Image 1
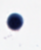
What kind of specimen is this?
Cervical Pap test under the microscope.
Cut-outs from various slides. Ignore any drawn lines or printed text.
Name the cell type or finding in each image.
Read as atypical squamous cells, cannot exclude HSIL (ASC-H).
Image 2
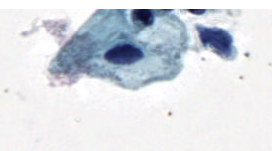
This shows intermediate squamous cell(s).
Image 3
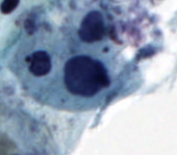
This shows HSIL.
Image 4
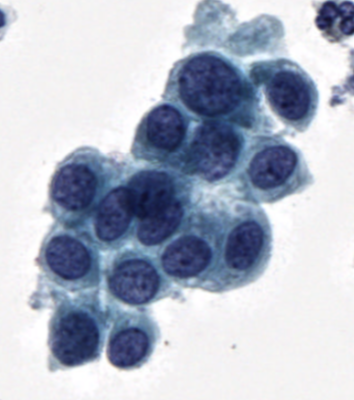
This shows HSIL.
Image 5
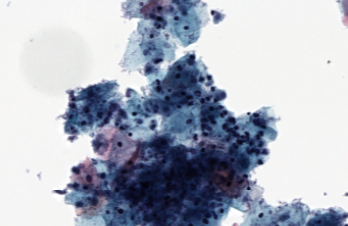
Seen here: Gardnerella vaginalis (category: organism).